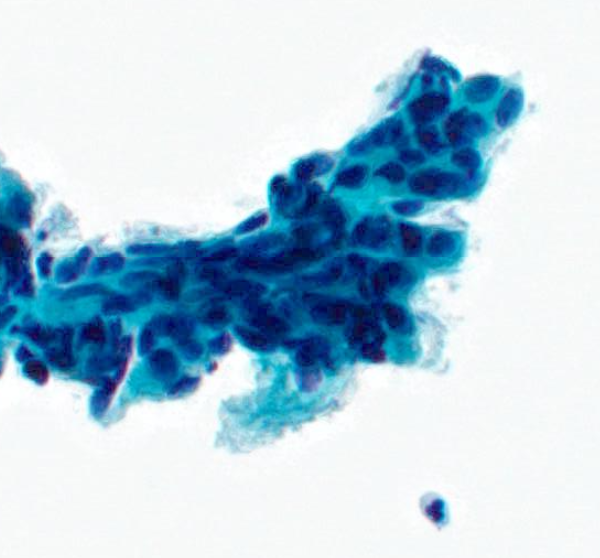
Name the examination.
Cervical cytology, Papanicolaou stain.
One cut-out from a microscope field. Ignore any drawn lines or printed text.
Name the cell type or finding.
Interpretation: squamous metaplasia.